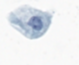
Gynecologic cytology (Pap test).
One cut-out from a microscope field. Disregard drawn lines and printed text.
Read as intermediate squamous cell(s).